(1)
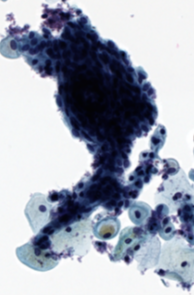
Gynecologic cytology (Pap test).
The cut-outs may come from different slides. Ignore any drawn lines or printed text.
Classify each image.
Interpretation: high-grade squamous intraepithelial lesion (HSIL).
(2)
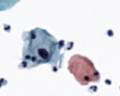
Seen here: low-grade squamous intraepithelial lesion (LSIL) (category: epithelial cell abnormality, squamous).
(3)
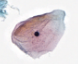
This shows superficial squamous cell(s).
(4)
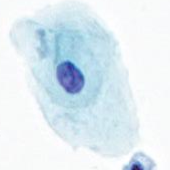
Interpretation: intermediate squamous cell(s).
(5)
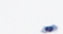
Polymorphonuclear neutrophil(s).
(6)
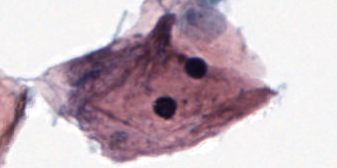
Seen here: superficial squamous cell(s) (category: normal cellular component).